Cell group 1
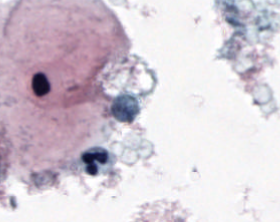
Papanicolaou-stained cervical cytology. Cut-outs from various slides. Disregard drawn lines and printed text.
Finding: Trichomonas vaginalis
Category: organism
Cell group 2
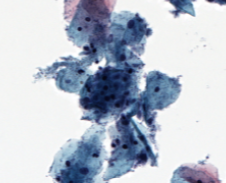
Finding: shift in flora suggestive of bacterial vaginosis
Category: organism
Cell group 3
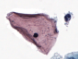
Finding: superficial squamous cell(s)
Category: normal cellular component
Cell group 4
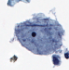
Finding: shift in flora suggestive of bacterial vaginosis
Category: organism
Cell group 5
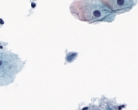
Finding: Trichomonas vaginalis
Category: organism
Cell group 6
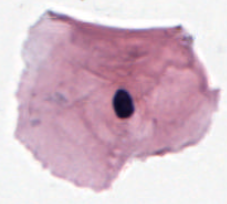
Finding: superficial squamous cell(s)
Category: normal cellular component